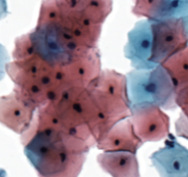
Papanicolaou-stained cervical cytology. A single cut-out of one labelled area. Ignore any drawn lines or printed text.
The finding here is superficial squamous cell(s).